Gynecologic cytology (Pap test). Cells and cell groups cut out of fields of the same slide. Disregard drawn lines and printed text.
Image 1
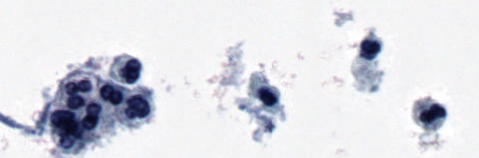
Read as polymorphonuclear neutrophil(s).
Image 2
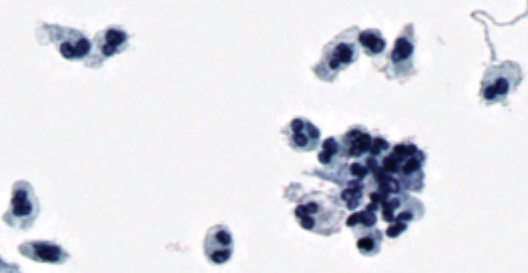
Read as polymorphonuclear neutrophil(s).
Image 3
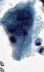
The finding here is LSIL.
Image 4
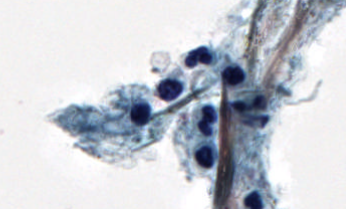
This shows polymorphonuclear neutrophil(s).
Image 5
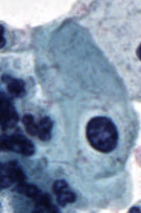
Interpretation: ASC-US.